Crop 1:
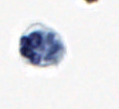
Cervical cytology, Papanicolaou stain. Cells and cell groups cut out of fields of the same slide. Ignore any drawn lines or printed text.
The finding here is polymorphonuclear neutrophil(s).
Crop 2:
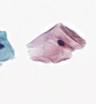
Seen here: superficial squamous cell(s) (category: normal cellular component).
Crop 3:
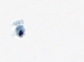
The finding here is polymorphonuclear neutrophil(s).